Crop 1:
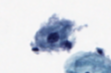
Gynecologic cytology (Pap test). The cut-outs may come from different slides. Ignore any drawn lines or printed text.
This shows shift in flora suggestive of bacterial vaginosis.
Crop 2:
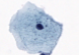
Seen here: superficial squamous cell(s) (category: normal cellular component).
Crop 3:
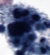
The finding here is atypical squamous cells, cannot exclude HSIL (ASC-H).
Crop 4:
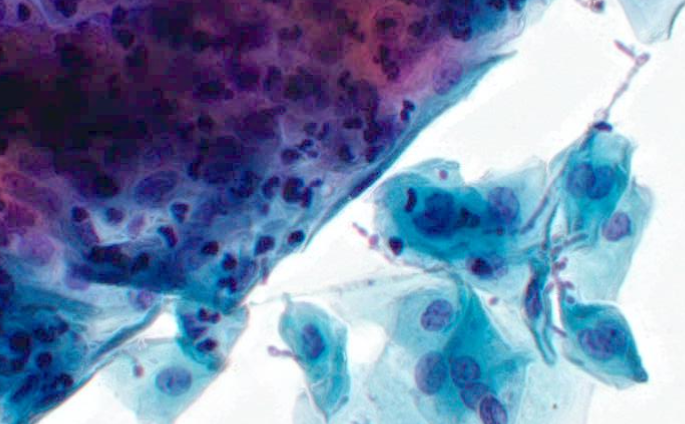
Seen here: fungal organisms morphologically consistent with Candida spp. (category: organism).
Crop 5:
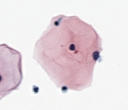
This shows superficial squamous cell(s).
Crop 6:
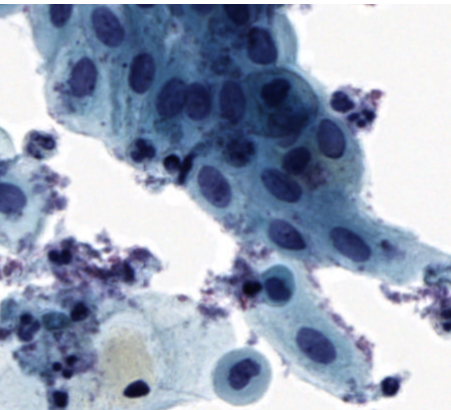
This shows atypical squamous cells, cannot exclude HSIL (ASC-H).
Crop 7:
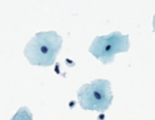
This shows intermediate squamous cell(s).
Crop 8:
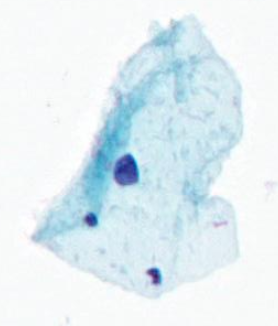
The finding here is superficial squamous cell(s).